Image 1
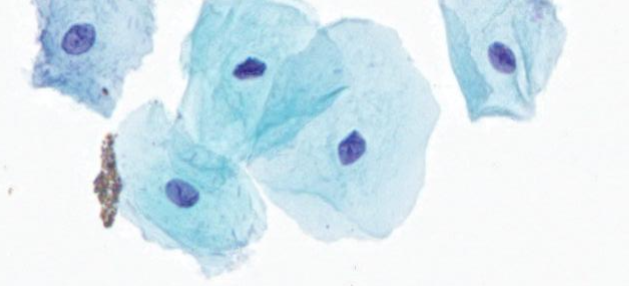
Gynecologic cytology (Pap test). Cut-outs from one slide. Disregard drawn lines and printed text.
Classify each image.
Intermediate squamous cell(s). Category: normal cellular component.
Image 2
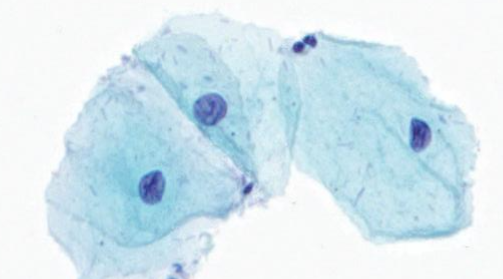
Read as intermediate squamous cell(s).
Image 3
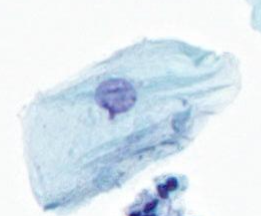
Seen here: intermediate squamous cell(s) (category: normal cellular component).
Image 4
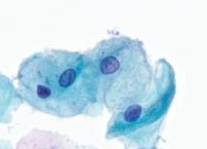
Seen here: intermediate squamous cell(s) (category: normal cellular component).
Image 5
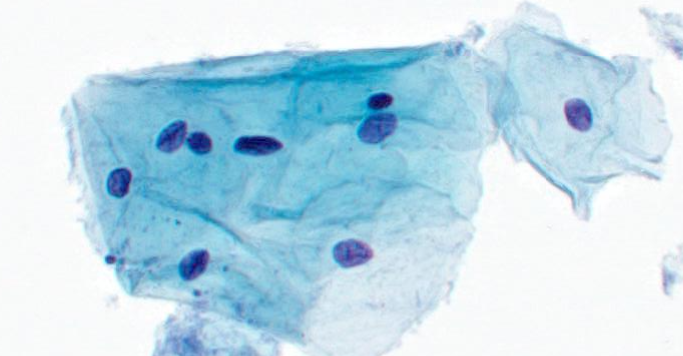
Intermediate squamous cell(s).